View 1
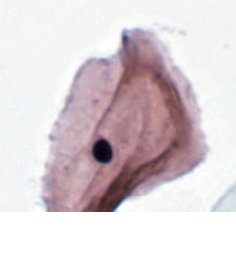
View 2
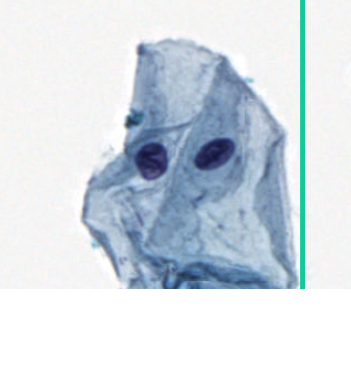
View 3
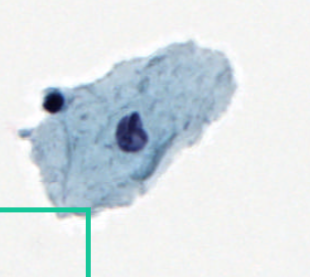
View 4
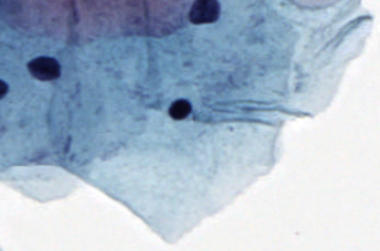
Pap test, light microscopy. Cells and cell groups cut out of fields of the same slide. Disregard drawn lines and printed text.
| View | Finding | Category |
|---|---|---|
| 1 | superficial squamous cell(s) | normal cellular component |
| 2 | intermediate squamous cell(s) | normal cellular component |
| 3 | intermediate squamous cell(s) | normal cellular component |
| 4 | superficial squamous cell(s) | normal cellular component |